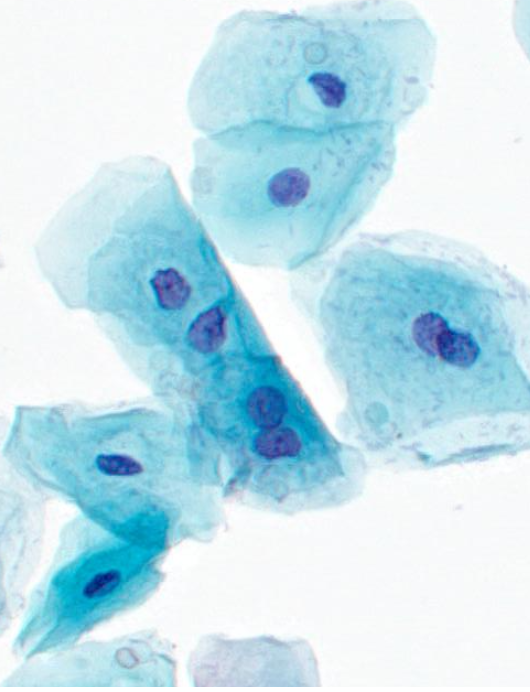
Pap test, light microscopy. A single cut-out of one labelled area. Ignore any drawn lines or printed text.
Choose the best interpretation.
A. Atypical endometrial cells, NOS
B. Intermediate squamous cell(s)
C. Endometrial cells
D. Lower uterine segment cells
B. Intermediate squamous cell(s)